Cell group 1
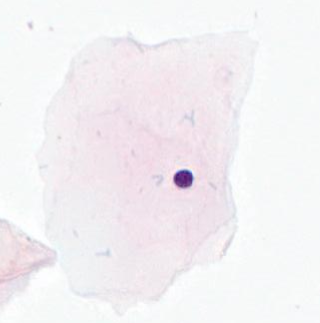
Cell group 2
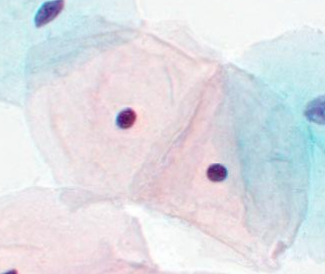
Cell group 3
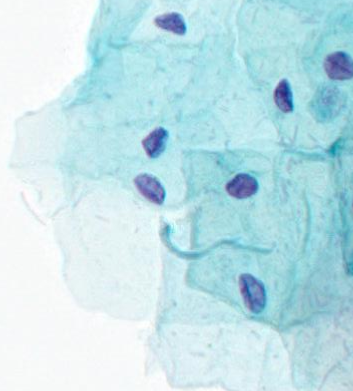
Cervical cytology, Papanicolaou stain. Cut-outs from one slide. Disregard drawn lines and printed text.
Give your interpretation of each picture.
Cell group 1: superficial squamous cell(s)
Cell group 2: superficial squamous cell(s)
Cell group 3: intermediate squamous cell(s)